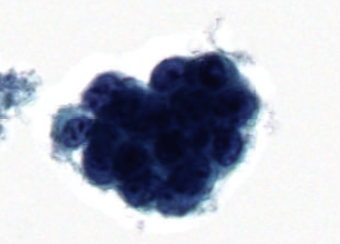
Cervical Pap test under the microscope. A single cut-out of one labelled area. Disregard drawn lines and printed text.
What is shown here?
Read as atypical endocervical cells, favor neoplastic.